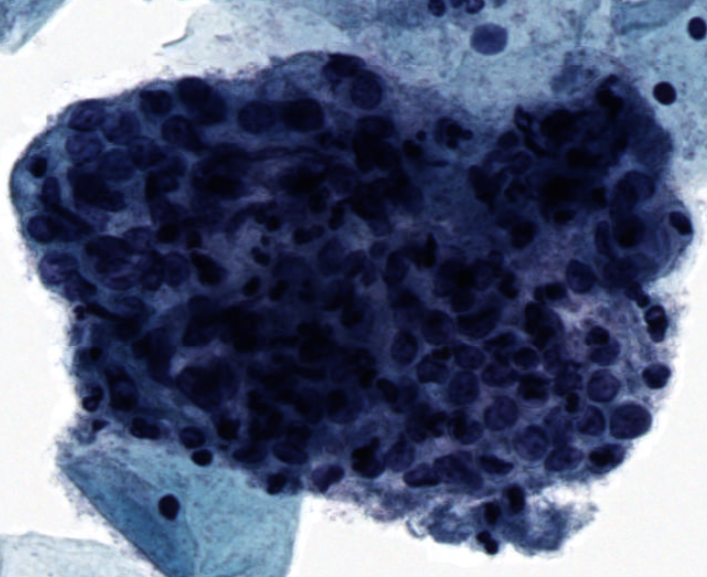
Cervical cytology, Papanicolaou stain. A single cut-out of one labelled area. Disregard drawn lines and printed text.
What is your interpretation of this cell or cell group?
Endocervical cell(s). Category: normal cellular component.